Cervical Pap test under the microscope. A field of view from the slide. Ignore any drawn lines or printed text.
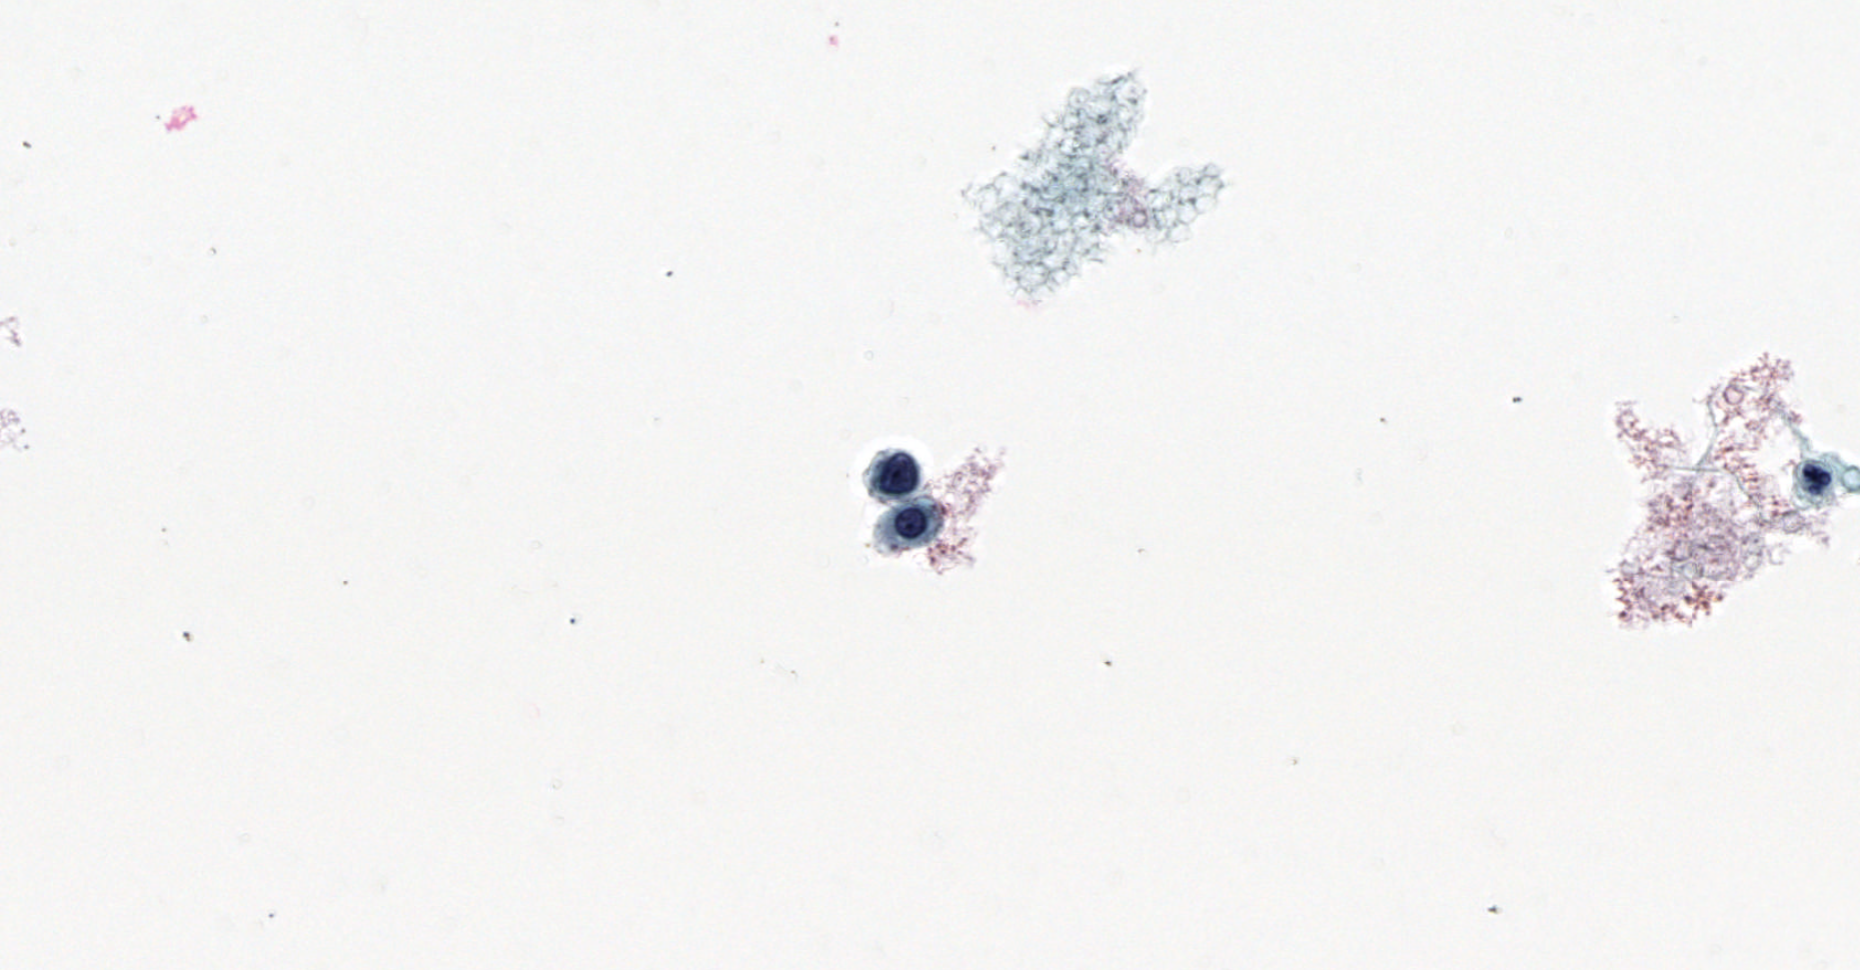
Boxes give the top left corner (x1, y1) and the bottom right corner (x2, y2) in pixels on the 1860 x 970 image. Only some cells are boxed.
Atypical squamous cells, cannot exclude HSIL (ASC-H) at x1=817, y1=434, x2=1004, y2=611